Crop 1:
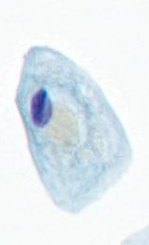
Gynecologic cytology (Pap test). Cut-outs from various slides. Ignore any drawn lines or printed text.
Seen here: superficial squamous cell(s) (category: normal cellular component).
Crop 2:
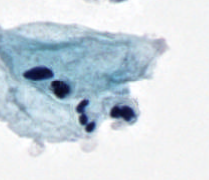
Interpretation: intermediate squamous cell(s).
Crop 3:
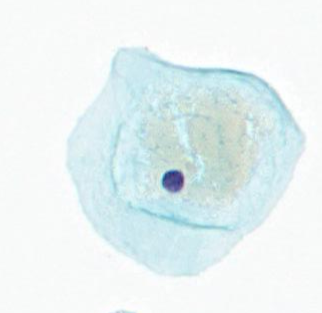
Superficial squamous cell(s).
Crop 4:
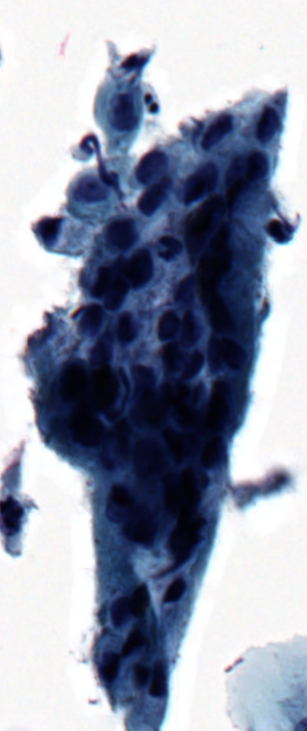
The finding here is endocervical cell(s).
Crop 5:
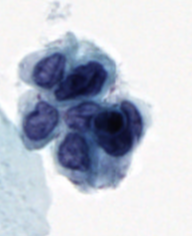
Seen here: high-grade squamous intraepithelial lesion (HSIL) (category: epithelial cell abnormality, squamous).